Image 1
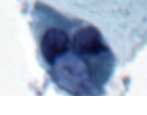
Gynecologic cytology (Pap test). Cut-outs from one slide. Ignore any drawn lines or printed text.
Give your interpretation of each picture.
The finding here is endocervical cell(s).
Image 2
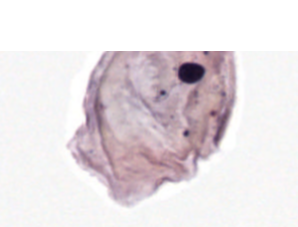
This shows superficial squamous cell(s).
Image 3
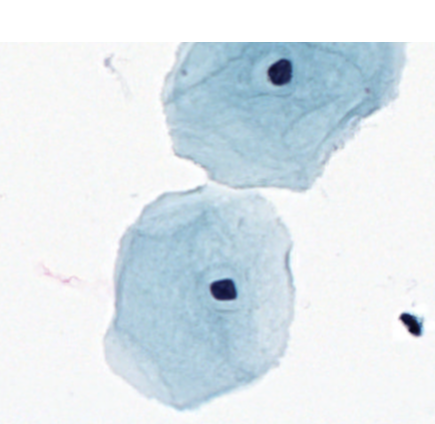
The finding here is intermediate squamous cell(s).
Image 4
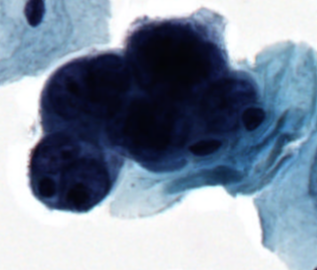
Interpretation: atypical glandular cells, favor neoplastic (AGC-FN).
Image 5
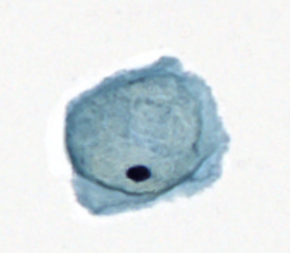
Interpretation: superficial squamous cell(s).
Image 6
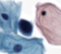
Atypical glandular cells, favor neoplastic (AGC-FN). Category: epithelial cell abnormality, glandular.